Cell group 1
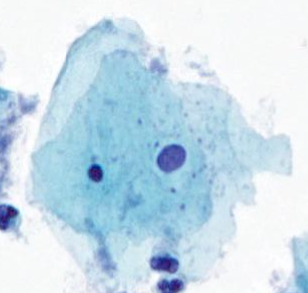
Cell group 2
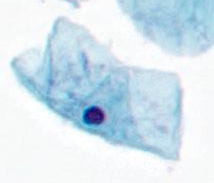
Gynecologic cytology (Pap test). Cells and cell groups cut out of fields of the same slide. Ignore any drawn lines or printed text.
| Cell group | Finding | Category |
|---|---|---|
| 1 | intermediate squamous cell(s) | normal cellular component |
| 2 | superficial squamous cell(s) | normal cellular component |